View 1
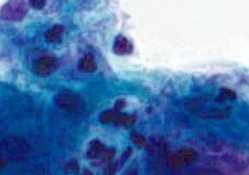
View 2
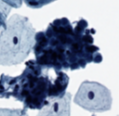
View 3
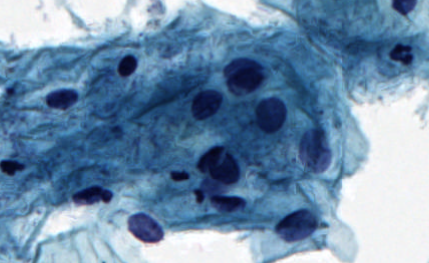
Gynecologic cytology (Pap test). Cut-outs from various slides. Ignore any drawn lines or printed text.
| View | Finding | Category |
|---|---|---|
| 1 | squamous cell(s) with repair | non-neoplastic finding |
| 2 | parabasal cell(s) | normal cellular component |
| 3 | ASC-US | epithelial cell abnormality, squamous |